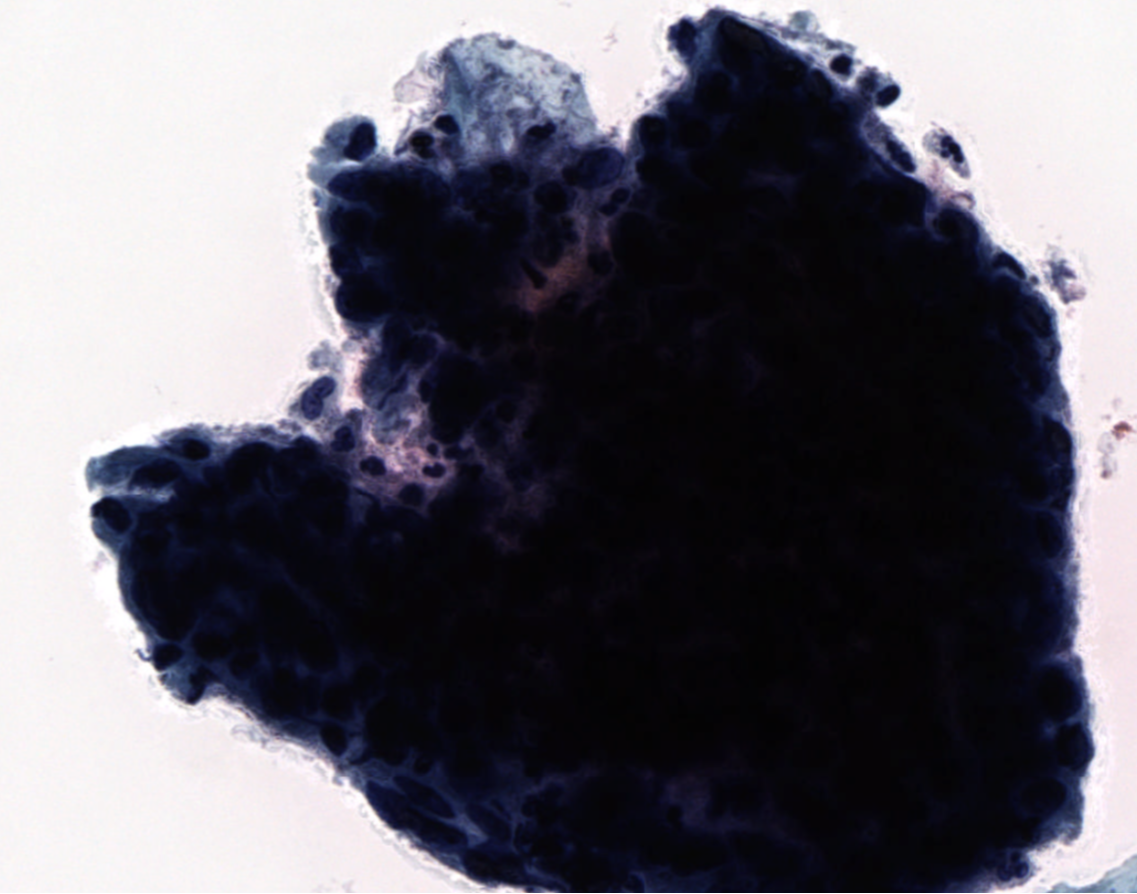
Cervical Pap test under the microscope.
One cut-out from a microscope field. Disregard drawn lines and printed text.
Read as squamous cell carcinoma (SCC).